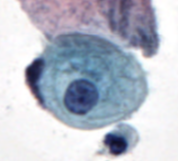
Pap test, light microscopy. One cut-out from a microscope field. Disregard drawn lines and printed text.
Parabasal cell(s).